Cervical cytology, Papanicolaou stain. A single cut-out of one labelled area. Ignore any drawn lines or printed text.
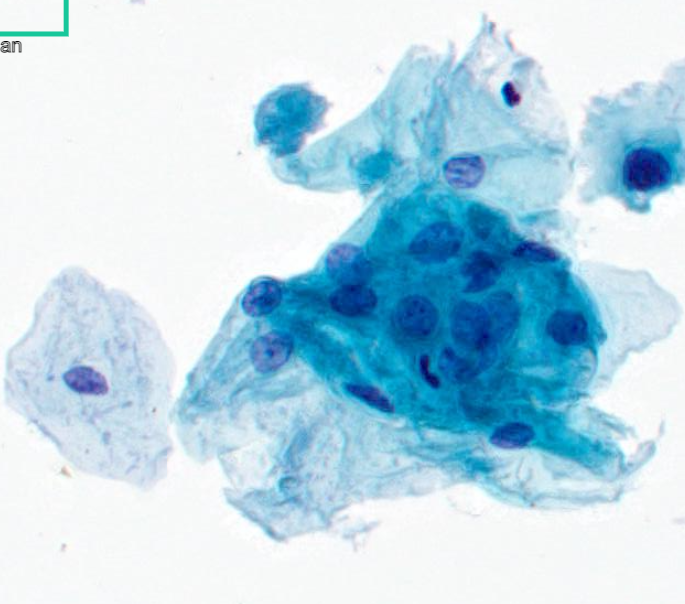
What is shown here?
Intermediate squamous cell(s). Category: normal cellular component.